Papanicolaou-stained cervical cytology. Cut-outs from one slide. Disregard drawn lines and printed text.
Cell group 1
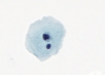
{"finding": "superficial squamous cell(s)", "category": "normal cellular component"}
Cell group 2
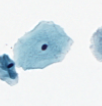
{"finding": "superficial squamous cell(s)", "category": "normal cellular component"}